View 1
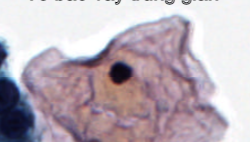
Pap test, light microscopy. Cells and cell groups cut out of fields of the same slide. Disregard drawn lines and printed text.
Interpretation: superficial squamous cell(s).
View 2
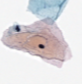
This shows superficial squamous cell(s).
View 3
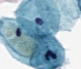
The finding here is intermediate squamous cell(s).
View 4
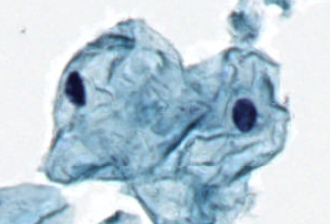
The finding here is intermediate squamous cell(s).
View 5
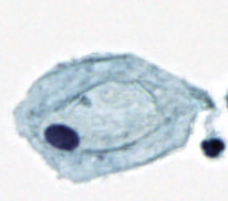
This shows intermediate squamous cell(s).
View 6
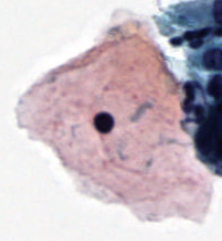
Read as superficial squamous cell(s).